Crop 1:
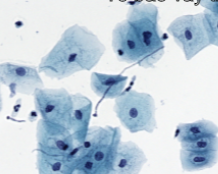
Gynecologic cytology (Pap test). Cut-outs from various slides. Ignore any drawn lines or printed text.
Read as fungal organisms morphologically consistent with Candida spp.
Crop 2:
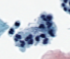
Neutrophil(s).
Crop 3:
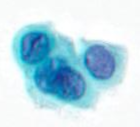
This shows basal cell(s).
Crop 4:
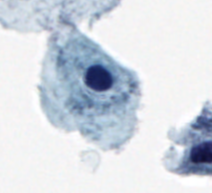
Superficial squamous cell(s).